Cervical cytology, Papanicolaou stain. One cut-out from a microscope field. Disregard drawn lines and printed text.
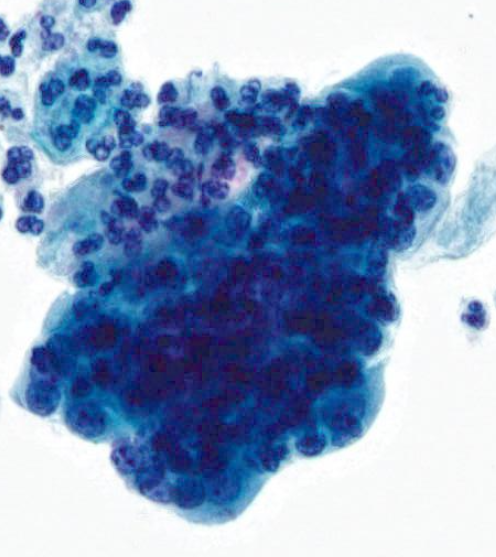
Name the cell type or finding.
Read as squamous metaplasia.